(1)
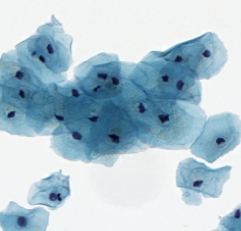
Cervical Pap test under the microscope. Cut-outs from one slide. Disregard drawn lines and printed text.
Seen here: intermediate squamous cell(s) (category: normal cellular component).
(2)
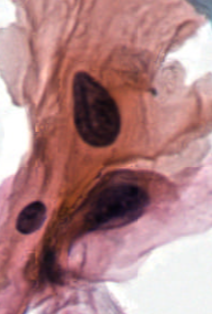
This shows LSIL.
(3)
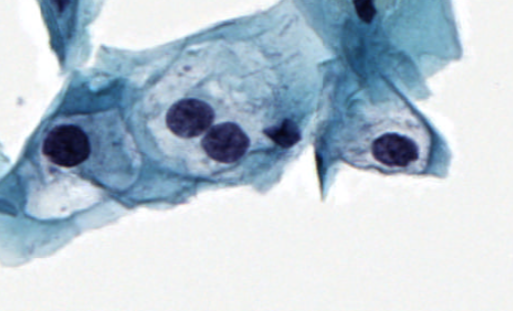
LSIL. Category: epithelial cell abnormality, squamous.
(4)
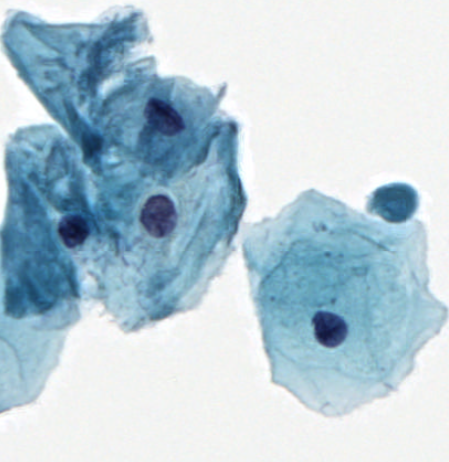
Seen here: intermediate squamous cell(s) (category: normal cellular component).
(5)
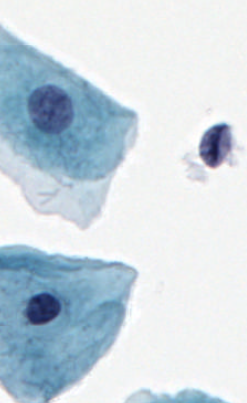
Read as intermediate squamous cell(s).